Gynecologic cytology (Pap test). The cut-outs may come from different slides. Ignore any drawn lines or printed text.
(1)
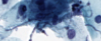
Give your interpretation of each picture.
This shows fungal organisms morphologically consistent with Candida spp.
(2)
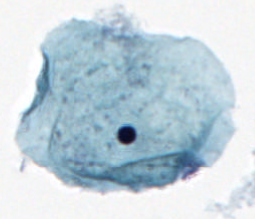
Read as superficial squamous cell(s).
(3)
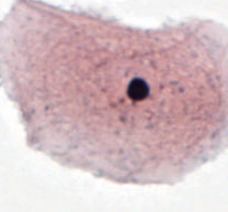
Seen here: superficial squamous cell(s) (category: normal cellular component).
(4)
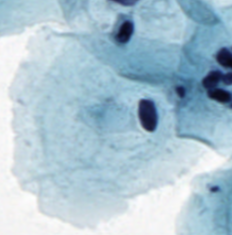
Read as superficial squamous cell(s).
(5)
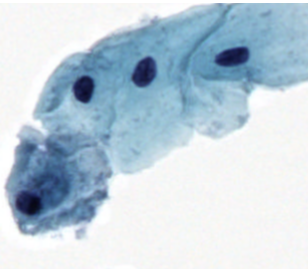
The finding here is intermediate squamous cell(s).